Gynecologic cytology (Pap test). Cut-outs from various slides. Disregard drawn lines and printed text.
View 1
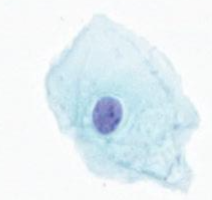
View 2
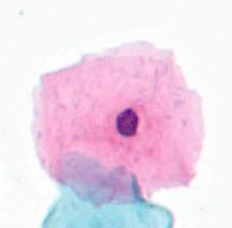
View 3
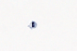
View 1: intermediate squamous cell(s)
View 2: superficial squamous cell(s)
View 3: neutrophil(s)